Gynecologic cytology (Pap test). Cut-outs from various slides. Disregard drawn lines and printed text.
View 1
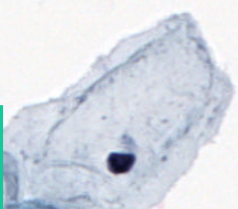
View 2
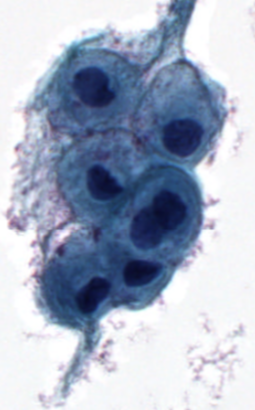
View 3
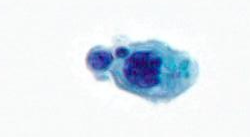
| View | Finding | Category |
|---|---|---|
| 1 | superficial squamous cell(s) | normal cellular component |
| 2 | LSIL | epithelial cell abnormality, squamous |
| 3 | HSIL | epithelial cell abnormality, squamous |